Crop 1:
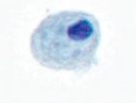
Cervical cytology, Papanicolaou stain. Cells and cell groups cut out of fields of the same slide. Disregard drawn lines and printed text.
This shows parabasal cell(s).
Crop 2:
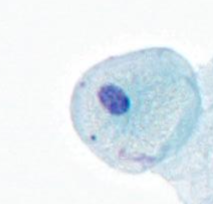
Interpretation: intermediate squamous cell(s).
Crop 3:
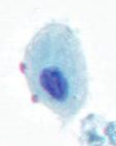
Parabasal cell(s). Category: normal cellular component.
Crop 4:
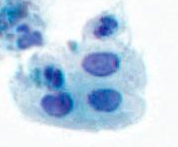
This shows squamous metaplasia.
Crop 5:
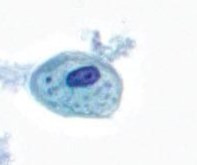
The finding here is squamous cell(s) with a perinuclear halo.